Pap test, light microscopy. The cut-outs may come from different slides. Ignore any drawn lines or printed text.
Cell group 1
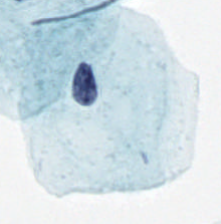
Interpretation: intermediate squamous cell(s).
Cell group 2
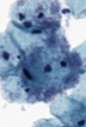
The finding here is Gardnerella vaginalis.
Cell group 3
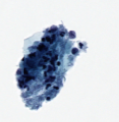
This shows neutrophil(s).
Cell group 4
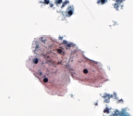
Read as superficial squamous cell(s).
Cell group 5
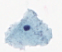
Interpretation: intermediate squamous cell(s).